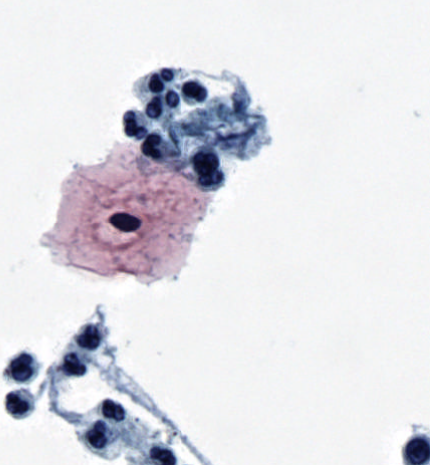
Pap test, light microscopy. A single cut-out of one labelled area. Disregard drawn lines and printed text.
{"finding": "squamous cell(s) with a perinuclear halo"}